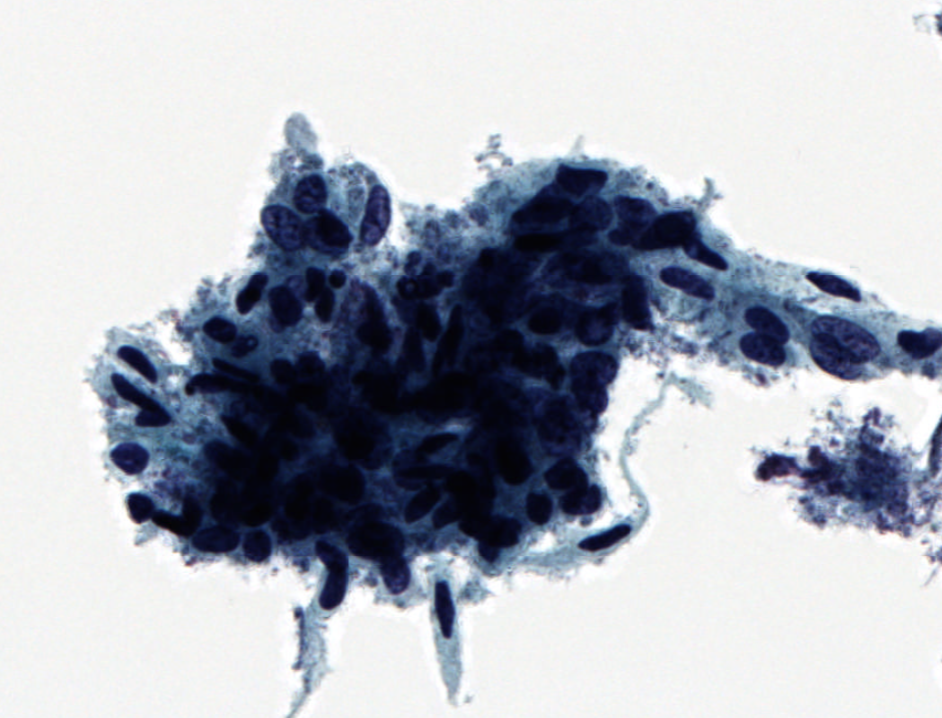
Cervical cytology, Papanicolaou stain.
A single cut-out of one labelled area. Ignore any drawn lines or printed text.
Finding: squamous cell carcinoma
Category: epithelial cell abnormality, squamous